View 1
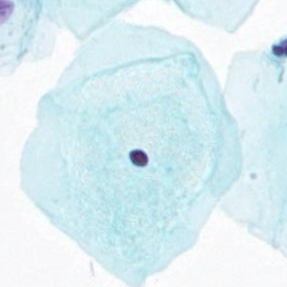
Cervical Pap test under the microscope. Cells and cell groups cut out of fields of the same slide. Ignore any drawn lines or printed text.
Finding: superficial squamous cell(s)
Category: normal cellular component
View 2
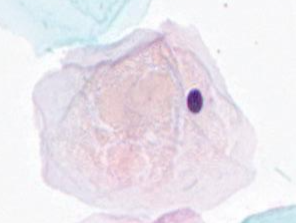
Finding: superficial squamous cell(s)
Category: normal cellular component